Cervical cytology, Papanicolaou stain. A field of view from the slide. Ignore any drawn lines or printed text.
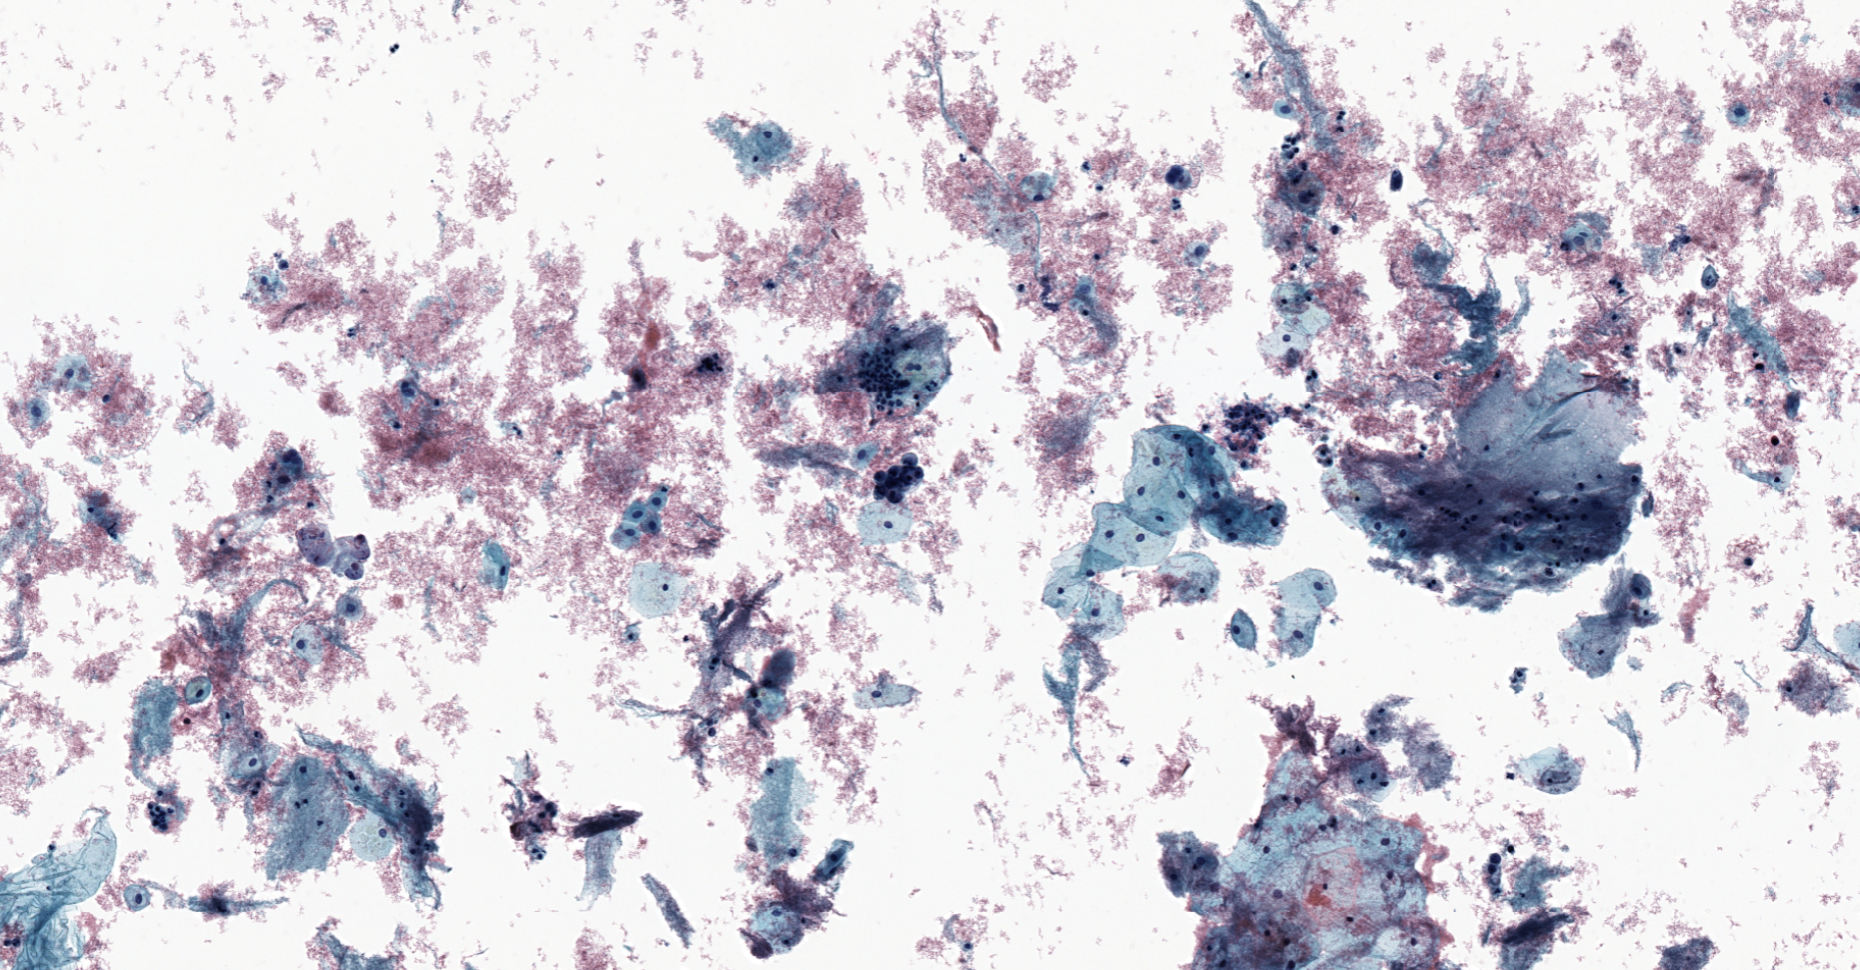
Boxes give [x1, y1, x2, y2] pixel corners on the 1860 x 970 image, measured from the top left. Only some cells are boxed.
Squamous metaplasia at [592, 467, 683, 568]
Squamous metaplasia at [1054, 272, 1114, 315]
Squamous metaplasia at [1184, 240, 1226, 277]
Squamous metaplasia at [1263, 92, 1318, 126]
Squamous metaplasia at [1542, 211, 1604, 261]
Squamous metaplasia at [1621, 562, 1679, 615]
Squamous metaplasia at [1719, 95, 1774, 139]